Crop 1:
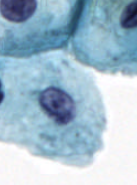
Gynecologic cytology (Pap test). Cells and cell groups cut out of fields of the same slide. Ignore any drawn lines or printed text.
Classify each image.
Interpretation: intermediate squamous cell(s).
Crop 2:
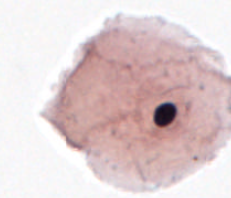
The finding here is superficial squamous cell(s).
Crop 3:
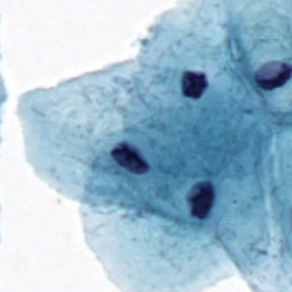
Seen here: intermediate squamous cell(s) (category: normal cellular component).
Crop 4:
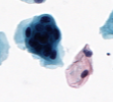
Atypical squamous cells of undetermined significance (ASC-US). Category: epithelial cell abnormality, squamous.
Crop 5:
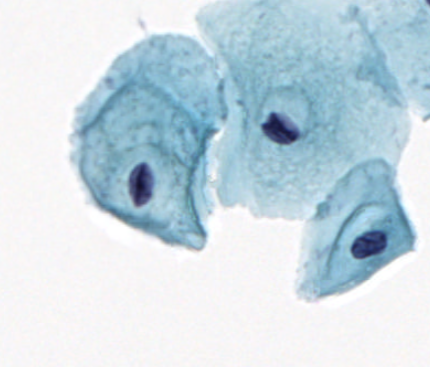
Intermediate squamous cell(s). Category: normal cellular component.
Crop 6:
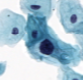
Read as LSIL.
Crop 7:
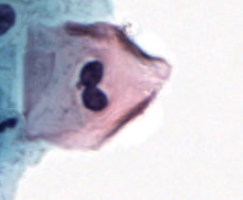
This shows atypical squamous cells of undetermined significance (ASC-US).
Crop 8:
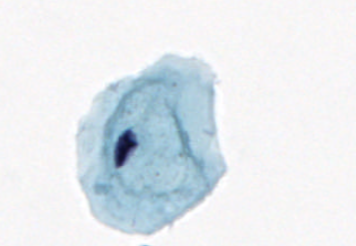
Read as superficial squamous cell(s).